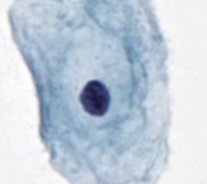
Gynecologic cytology (Pap test).
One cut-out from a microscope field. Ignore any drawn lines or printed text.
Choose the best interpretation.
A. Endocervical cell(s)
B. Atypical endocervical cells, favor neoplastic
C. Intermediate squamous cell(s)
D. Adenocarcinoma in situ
C. Intermediate squamous cell(s)